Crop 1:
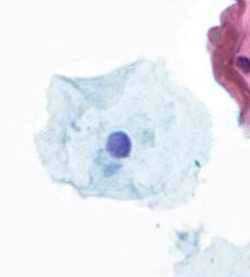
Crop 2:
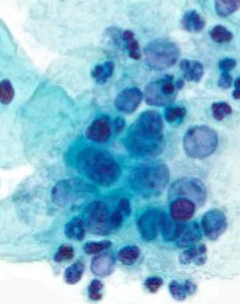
Gynecologic cytology (Pap test).
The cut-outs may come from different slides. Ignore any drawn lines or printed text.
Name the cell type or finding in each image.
Crop 1: intermediate squamous cell(s)
Crop 2: endocervical cell(s)